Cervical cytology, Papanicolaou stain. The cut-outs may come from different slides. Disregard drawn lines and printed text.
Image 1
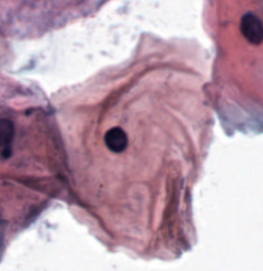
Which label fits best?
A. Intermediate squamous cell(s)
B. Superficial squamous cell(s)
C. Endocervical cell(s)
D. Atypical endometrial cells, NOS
B. Superficial squamous cell(s)
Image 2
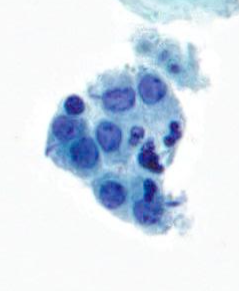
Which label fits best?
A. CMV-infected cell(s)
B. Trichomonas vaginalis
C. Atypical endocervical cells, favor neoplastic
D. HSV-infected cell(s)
B. Trichomonas vaginalis